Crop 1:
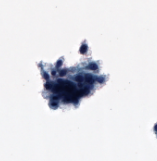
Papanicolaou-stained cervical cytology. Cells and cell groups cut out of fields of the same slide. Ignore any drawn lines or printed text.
{"finding": "ASC-H", "category": "epithelial cell abnormality, squamous"}
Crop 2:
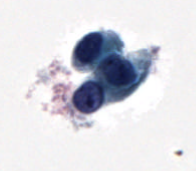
{"finding": "squamous metaplasia", "category": "non-neoplastic finding"}